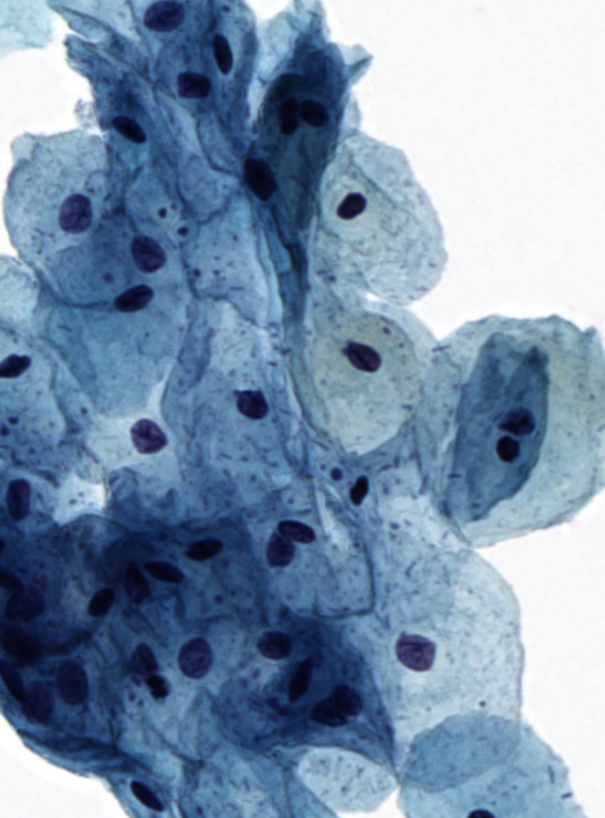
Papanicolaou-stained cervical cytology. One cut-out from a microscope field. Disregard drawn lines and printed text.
Finding: intermediate squamous cell(s)
Category: normal cellular component